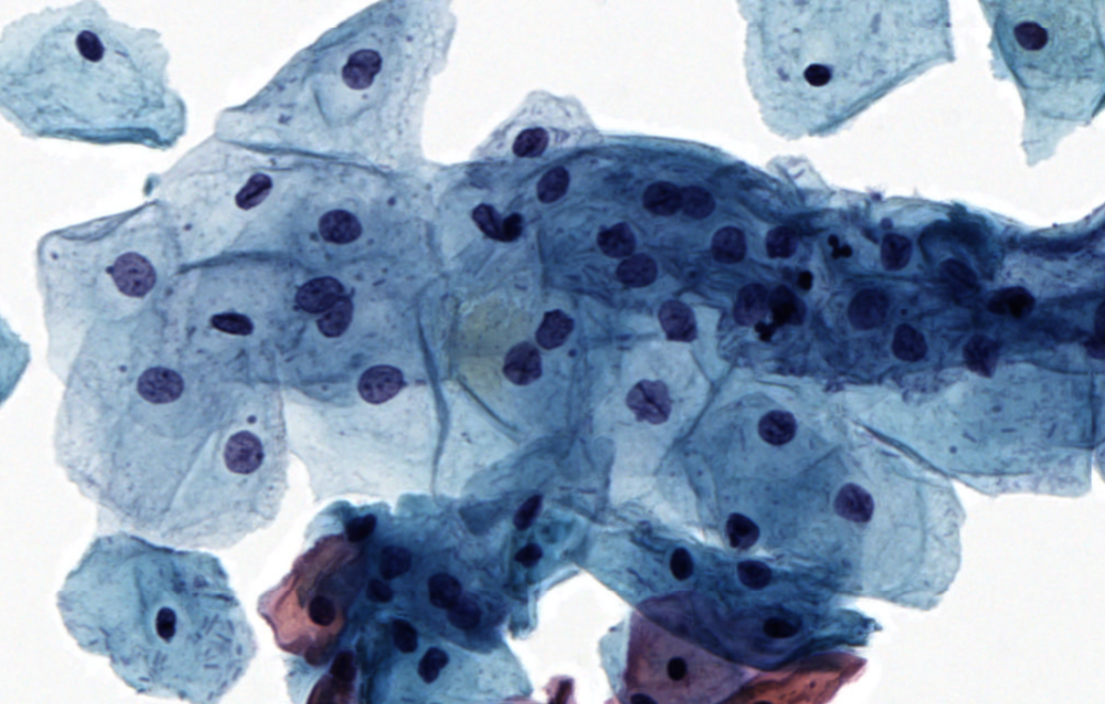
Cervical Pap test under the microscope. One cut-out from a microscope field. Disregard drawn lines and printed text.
Squamous cell(s) with repair. Category: non-neoplastic finding.